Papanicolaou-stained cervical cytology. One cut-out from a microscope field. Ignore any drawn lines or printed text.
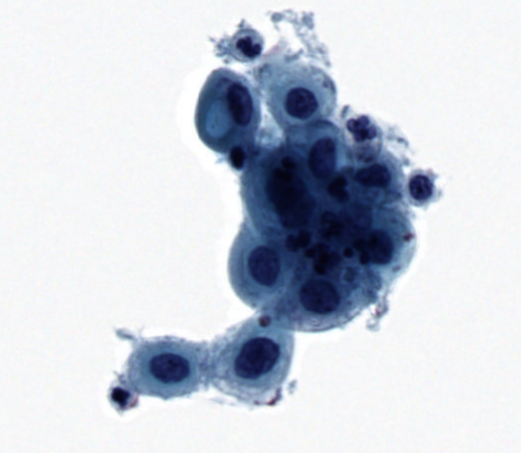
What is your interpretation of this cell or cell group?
Squamous metaplasia.